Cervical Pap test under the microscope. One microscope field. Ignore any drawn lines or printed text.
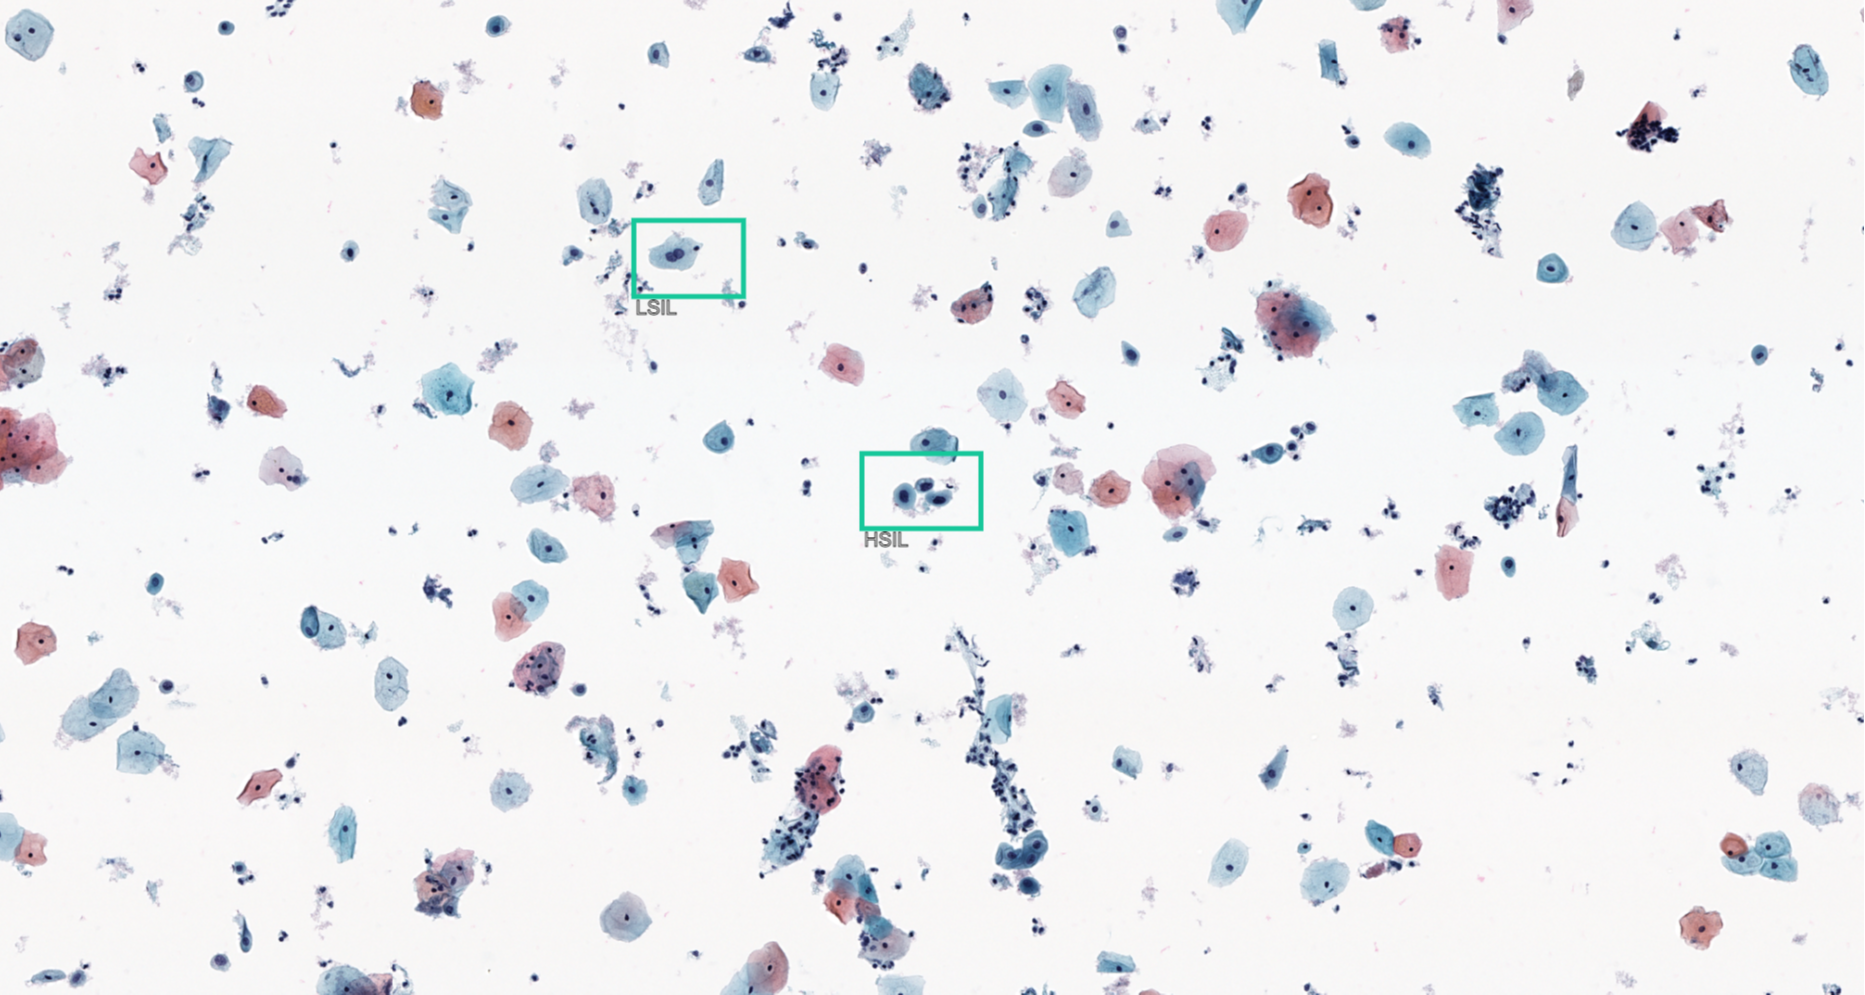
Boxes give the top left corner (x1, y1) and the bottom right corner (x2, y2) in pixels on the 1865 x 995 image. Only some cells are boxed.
Low-grade squamous intraepithelial lesion (LSIL) at x1=634, y1=221, x2=744, y2=297
HSIL at x1=862, y1=454, x2=981, y2=529
Low-grade squamous intraepithelial lesion (LSIL) at x1=967, y1=817, x2=1084, y2=893
HSIL at x1=1083, y1=314, x2=1199, y2=387
Atypical squamous cells of undetermined significance (ASC-US) at x1=1140, y1=515, x2=1207, y2=560
HSIL at x1=1254, y1=405, x2=1350, y2=468